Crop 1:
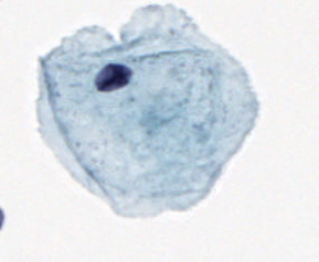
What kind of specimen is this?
Cervical Pap test under the microscope.
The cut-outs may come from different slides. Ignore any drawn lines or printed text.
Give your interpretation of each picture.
The finding here is intermediate squamous cell(s).
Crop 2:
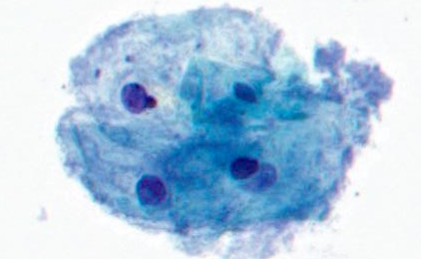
Seen here: Gardnerella vaginalis (category: organism).
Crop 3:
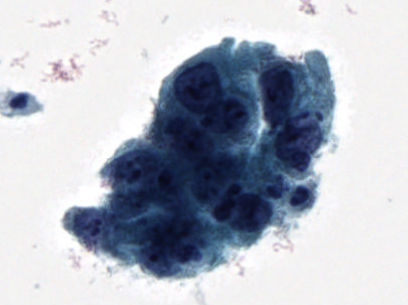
Seen here: HSIL (category: epithelial cell abnormality, squamous).
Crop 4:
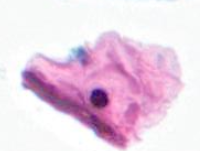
Superficial squamous cell(s). Category: normal cellular component.